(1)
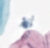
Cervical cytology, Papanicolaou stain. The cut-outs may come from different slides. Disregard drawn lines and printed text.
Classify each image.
This shows Trichomonas vaginalis.
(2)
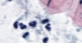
This shows polymorphonuclear neutrophil(s).
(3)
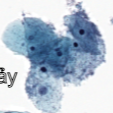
Interpretation: shift in flora suggestive of bacterial vaginosis.
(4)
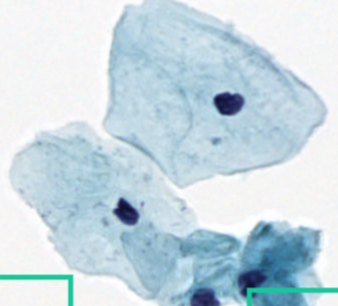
Superficial squamous cell(s).